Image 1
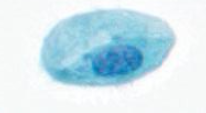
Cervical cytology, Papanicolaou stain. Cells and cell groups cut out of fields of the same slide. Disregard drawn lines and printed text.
Finding: atypical squamous cells, cannot exclude HSIL (ASC-H)
Category: epithelial cell abnormality, squamous
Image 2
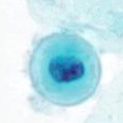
Finding: squamous metaplasia
Category: non-neoplastic finding
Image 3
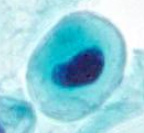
Finding: atypical squamous cells, cannot exclude HSIL (ASC-H)
Category: epithelial cell abnormality, squamous